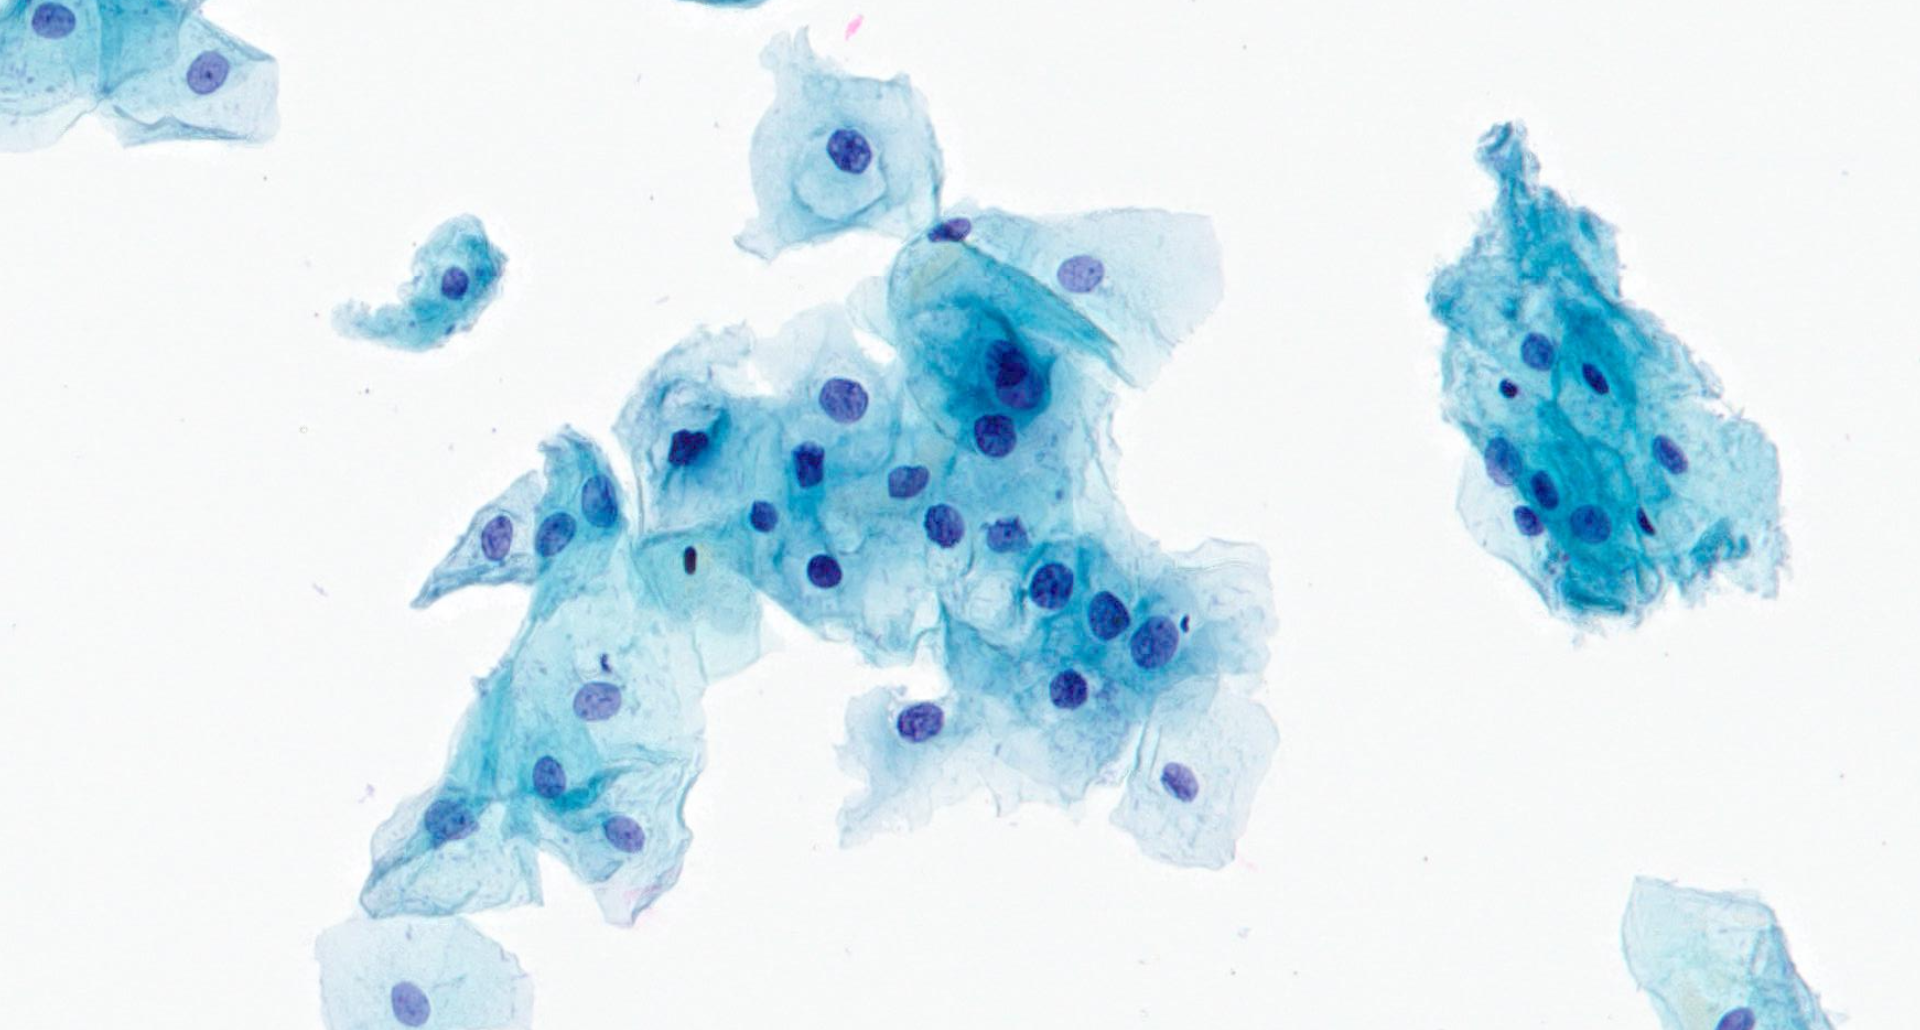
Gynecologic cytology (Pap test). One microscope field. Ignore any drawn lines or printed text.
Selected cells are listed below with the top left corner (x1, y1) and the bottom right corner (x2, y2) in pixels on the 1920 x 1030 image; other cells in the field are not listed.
- x1=313, y1=200, x2=532, y2=388: atypical squamous cells of undetermined significance (ASC-US)
- x1=347, y1=36, x2=1311, y2=929: intermediate squamous cell(s)
- x1=729, y1=20, x2=968, y2=279: atypical squamous cells of undetermined significance (ASC-US)
- x1=1394, y1=92, x2=1812, y2=663: intermediate squamous cell(s)